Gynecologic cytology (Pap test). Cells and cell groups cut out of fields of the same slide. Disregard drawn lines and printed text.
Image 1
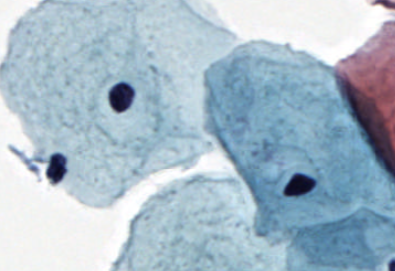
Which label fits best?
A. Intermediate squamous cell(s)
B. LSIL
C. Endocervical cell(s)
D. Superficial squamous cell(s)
A. Intermediate squamous cell(s)
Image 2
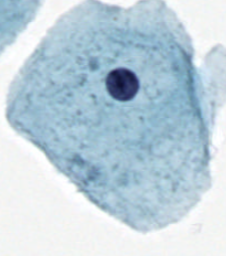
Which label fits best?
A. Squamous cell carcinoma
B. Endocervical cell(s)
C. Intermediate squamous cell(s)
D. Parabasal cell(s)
C. Intermediate squamous cell(s)